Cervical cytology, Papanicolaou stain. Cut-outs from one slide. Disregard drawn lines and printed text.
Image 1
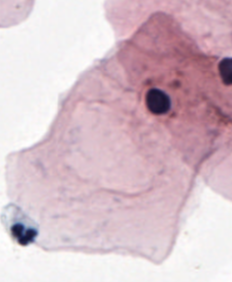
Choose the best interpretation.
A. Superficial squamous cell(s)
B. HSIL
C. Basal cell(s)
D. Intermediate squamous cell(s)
A. Superficial squamous cell(s)
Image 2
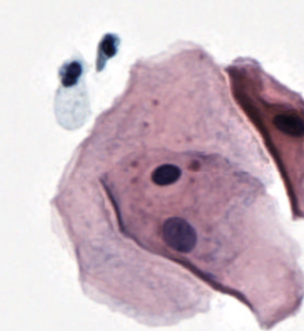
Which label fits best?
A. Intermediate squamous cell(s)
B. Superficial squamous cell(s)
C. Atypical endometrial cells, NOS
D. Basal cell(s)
B. Superficial squamous cell(s)
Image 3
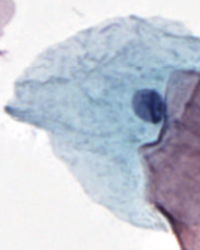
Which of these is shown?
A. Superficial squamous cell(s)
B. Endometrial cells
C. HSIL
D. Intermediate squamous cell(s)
D. Intermediate squamous cell(s)